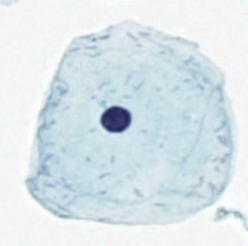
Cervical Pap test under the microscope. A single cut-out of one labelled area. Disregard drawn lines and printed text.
Finding: intermediate squamous cell(s)
Category: normal cellular component